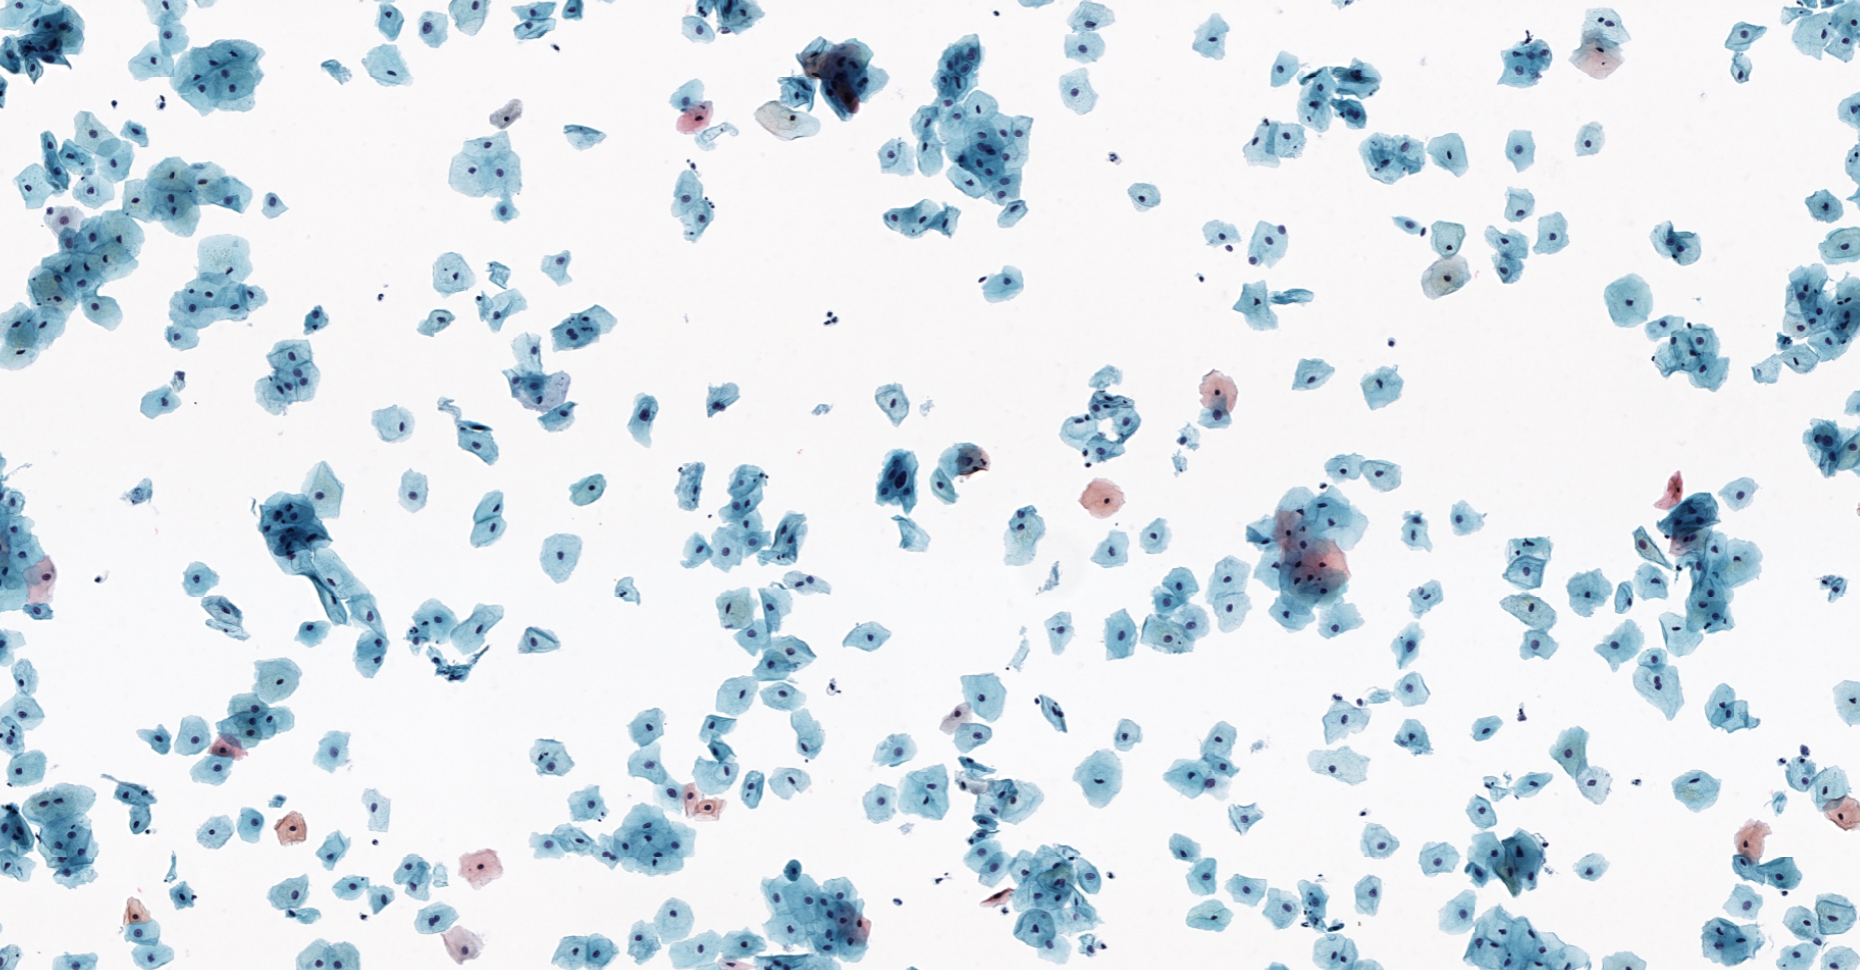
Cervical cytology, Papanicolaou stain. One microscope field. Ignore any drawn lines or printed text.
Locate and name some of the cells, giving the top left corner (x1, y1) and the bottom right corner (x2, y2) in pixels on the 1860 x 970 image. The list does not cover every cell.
- x1=850, y1=436, x2=968, y2=534: ASC-H